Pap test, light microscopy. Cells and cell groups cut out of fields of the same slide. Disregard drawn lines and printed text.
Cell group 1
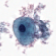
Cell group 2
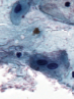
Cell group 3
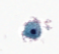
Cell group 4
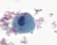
Cell group 1: squamous metaplasia
Cell group 2: squamous metaplasia
Cell group 3: squamous metaplasia
Cell group 4: squamous metaplasia